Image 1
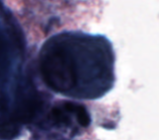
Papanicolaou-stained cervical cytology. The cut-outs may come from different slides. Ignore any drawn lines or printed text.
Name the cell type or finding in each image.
This shows squamous metaplasia.
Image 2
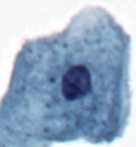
Intermediate squamous cell(s). Category: normal cellular component.
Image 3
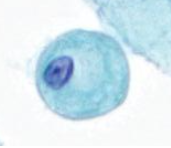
The finding here is squamous metaplasia.
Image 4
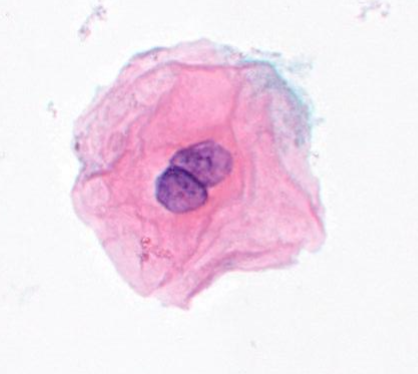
Low-grade squamous intraepithelial lesion (LSIL). Category: epithelial cell abnormality, squamous.
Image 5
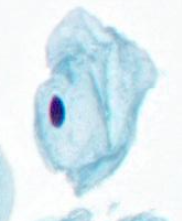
Seen here: superficial squamous cell(s) (category: normal cellular component).
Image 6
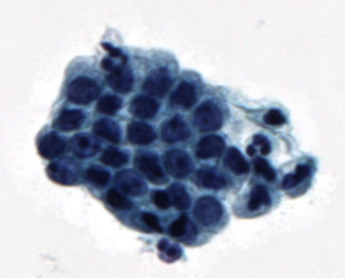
Interpretation: endocervical cell(s).
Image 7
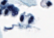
Interpretation: neutrophil(s).
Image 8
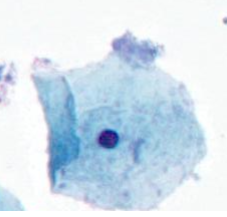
Read as superficial squamous cell(s).